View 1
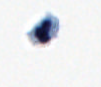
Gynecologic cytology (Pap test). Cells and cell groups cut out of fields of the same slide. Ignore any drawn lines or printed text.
Interpretation: neutrophil(s).
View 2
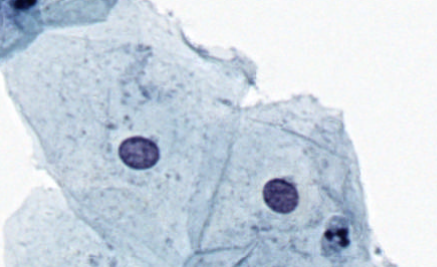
Intermediate squamous cell(s). Category: normal cellular component.